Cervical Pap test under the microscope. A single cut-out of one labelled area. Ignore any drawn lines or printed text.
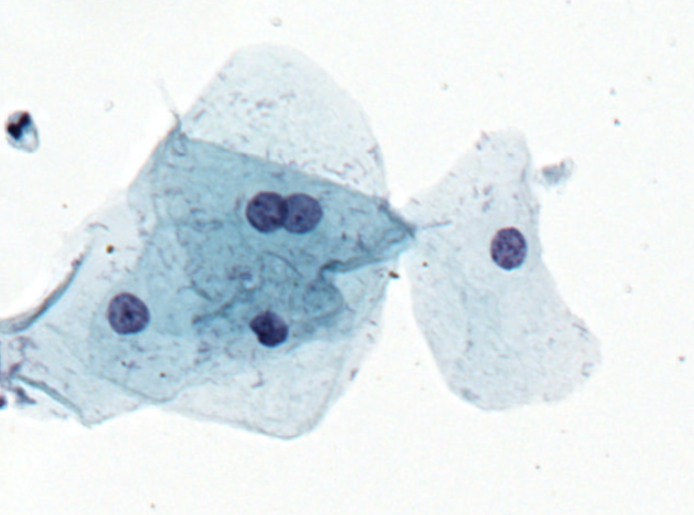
This shows intermediate squamous cell(s).